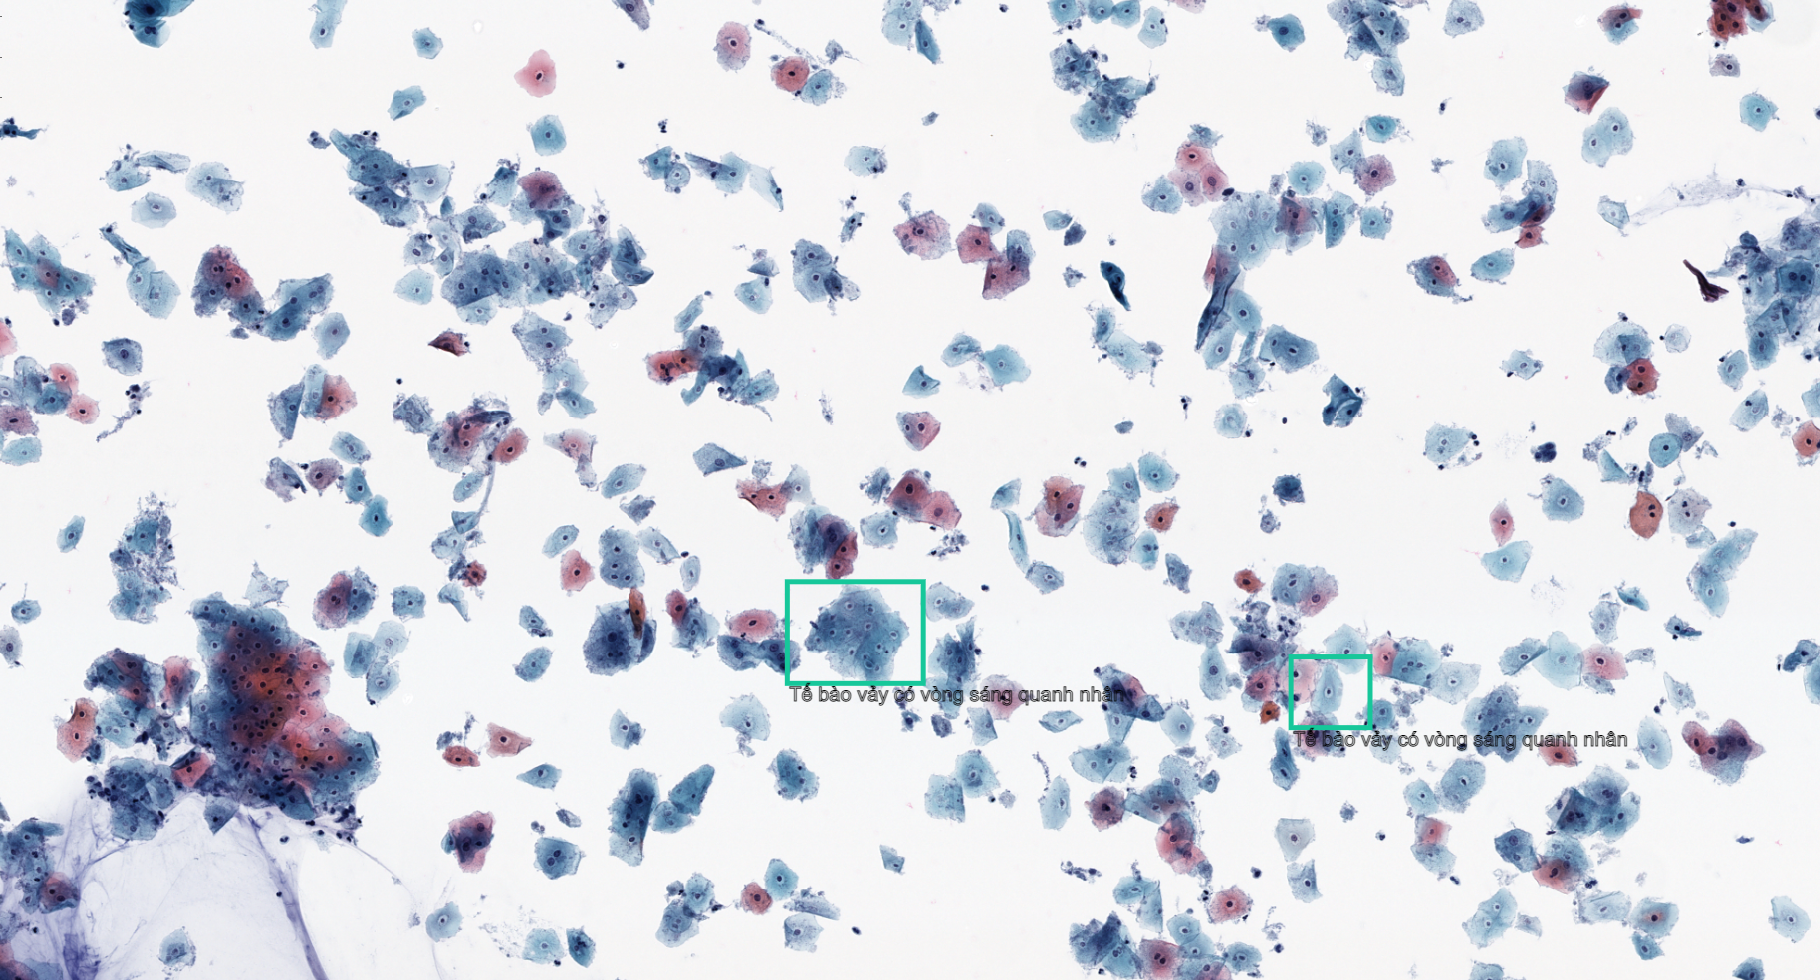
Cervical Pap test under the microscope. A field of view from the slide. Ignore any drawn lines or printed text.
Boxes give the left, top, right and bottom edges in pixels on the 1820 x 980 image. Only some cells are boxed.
- left=341, top=654, right=422, bottom=716: squamous cell(s) with a perinuclear halo
- left=787, top=582, right=923, bottom=683: squamous cell(s) with a perinuclear halo
- left=1291, top=657, right=1370, bottom=728: squamous cell(s) with a perinuclear halo